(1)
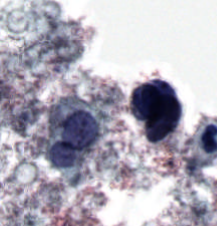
Cervical Pap test under the microscope.
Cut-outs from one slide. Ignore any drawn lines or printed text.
The finding here is high-grade squamous intraepithelial lesion (HSIL).
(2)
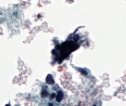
The finding here is high-grade squamous intraepithelial lesion (HSIL).